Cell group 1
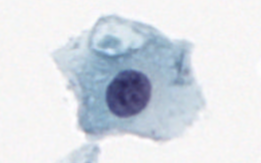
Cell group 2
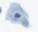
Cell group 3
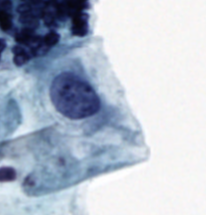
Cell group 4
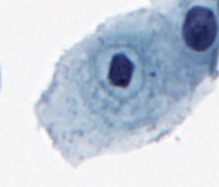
Gynecologic cytology (Pap test).
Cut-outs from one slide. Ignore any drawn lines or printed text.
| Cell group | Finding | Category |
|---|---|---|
| 1 | squamous cell(s) with repair | non-neoplastic finding |
| 2 | squamous cell(s) with a perinuclear halo | - |
| 3 | squamous cell(s) with repair | non-neoplastic finding |
| 4 | squamous cell(s) with a perinuclear halo | - |